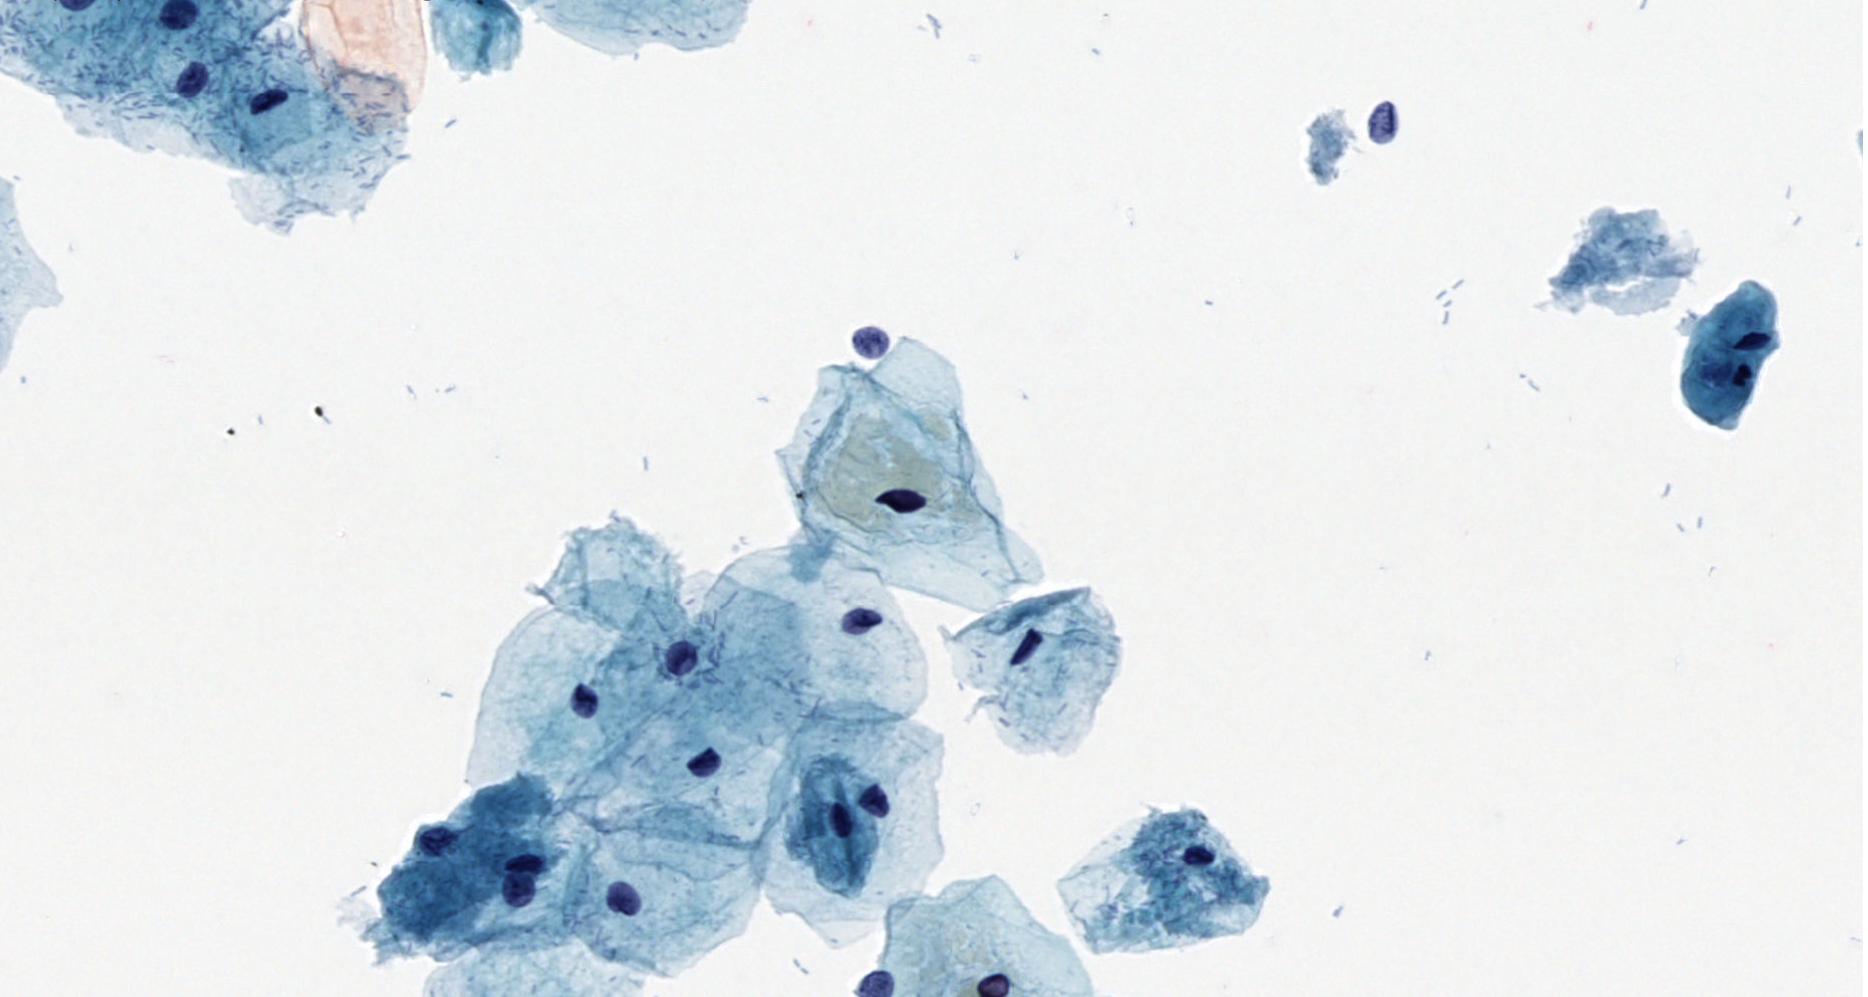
Gynecologic cytology (Pap test).
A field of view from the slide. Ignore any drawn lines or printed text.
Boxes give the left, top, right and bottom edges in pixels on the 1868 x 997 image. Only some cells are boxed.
Superficial squamous cell(s) at left=694, top=341, right=1052, bottom=759